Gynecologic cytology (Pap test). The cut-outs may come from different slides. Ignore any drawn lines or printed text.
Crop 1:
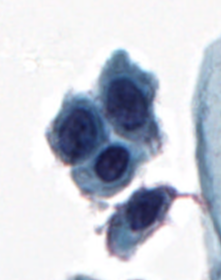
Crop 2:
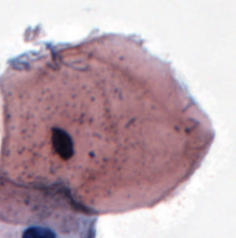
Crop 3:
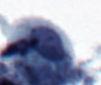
Crop 1: ASC-H
Crop 2: superficial squamous cell(s)
Crop 3: ASC-H